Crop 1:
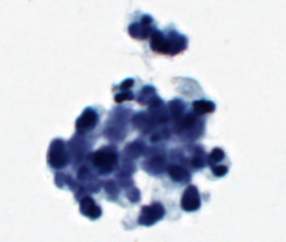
Papanicolaou-stained cervical cytology.
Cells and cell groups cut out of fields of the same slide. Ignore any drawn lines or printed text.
Finding: polymorphonuclear neutrophil(s)
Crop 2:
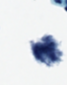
Finding: bacteria morphologically consistent with Actinomyces spp.
Category: organism